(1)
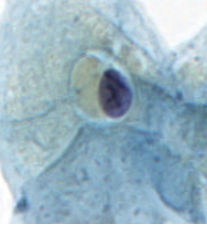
Papanicolaou-stained cervical cytology.
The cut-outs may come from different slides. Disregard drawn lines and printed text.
Interpretation: intermediate squamous cell(s).
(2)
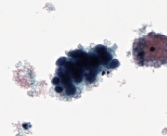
Interpretation: atypical glandular cells, not otherwise specified (AGC-NOS).
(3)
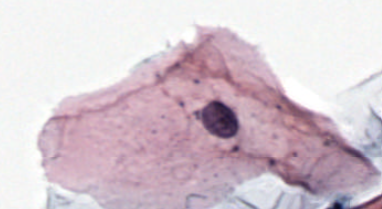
The finding here is superficial squamous cell(s).
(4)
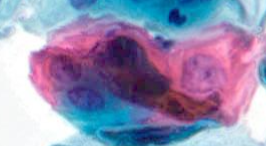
This shows atypical squamous cells of undetermined significance (ASC-US).